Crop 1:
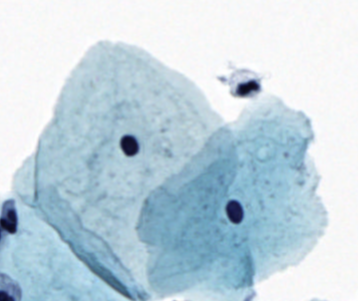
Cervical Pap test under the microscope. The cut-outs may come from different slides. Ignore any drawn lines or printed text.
Finding: superficial squamous cell(s)
Category: normal cellular component
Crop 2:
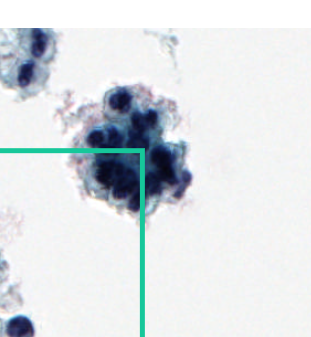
Finding: polymorphonuclear neutrophil(s)
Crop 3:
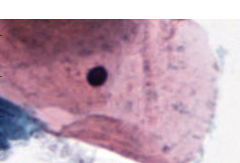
Finding: superficial squamous cell(s)
Category: normal cellular component
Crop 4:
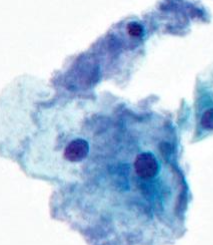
Finding: Gardnerella vaginalis
Category: organism